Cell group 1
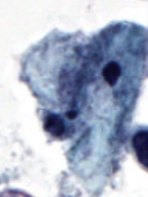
Gynecologic cytology (Pap test).
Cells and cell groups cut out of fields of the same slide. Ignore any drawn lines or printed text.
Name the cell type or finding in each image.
This shows intermediate squamous cell(s).
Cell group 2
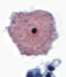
Interpretation: superficial squamous cell(s).